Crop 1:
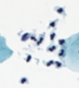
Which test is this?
Cervical cytology, Papanicolaou stain.
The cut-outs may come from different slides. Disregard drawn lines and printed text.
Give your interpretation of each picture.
This shows neutrophil(s).
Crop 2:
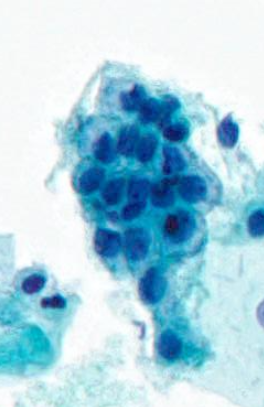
Seen here: squamous metaplasia (category: non-neoplastic finding).